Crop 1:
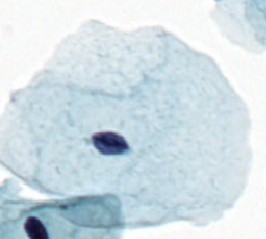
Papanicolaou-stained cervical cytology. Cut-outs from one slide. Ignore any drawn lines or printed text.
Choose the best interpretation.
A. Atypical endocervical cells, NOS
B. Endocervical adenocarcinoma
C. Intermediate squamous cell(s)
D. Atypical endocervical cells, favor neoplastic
C. Intermediate squamous cell(s)
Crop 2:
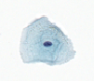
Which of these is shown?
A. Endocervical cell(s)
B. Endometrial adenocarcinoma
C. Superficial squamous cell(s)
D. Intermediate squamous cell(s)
C. Superficial squamous cell(s)
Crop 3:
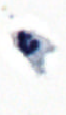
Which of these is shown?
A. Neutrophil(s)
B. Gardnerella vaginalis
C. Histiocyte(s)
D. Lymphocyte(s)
A. Neutrophil(s)